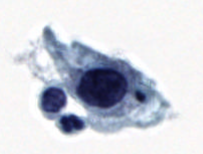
Cervical Pap test under the microscope.
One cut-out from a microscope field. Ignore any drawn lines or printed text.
Finding: high-grade squamous intraepithelial lesion (HSIL)
Category: epithelial cell abnormality, squamous